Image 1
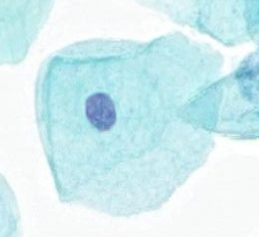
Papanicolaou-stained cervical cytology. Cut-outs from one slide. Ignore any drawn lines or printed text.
{"finding": "intermediate squamous cell(s)", "category": "normal cellular component"}
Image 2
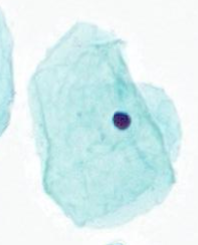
{"finding": "superficial squamous cell(s)", "category": "normal cellular component"}